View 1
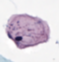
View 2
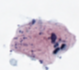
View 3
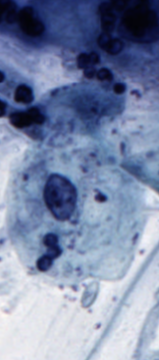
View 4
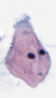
Cervical Pap test under the microscope.
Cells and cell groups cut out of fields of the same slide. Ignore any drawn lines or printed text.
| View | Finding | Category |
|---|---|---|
| 1 | superficial squamous cell(s) | normal cellular component |
| 2 | superficial squamous cell(s) | normal cellular component |
| 3 | intermediate squamous cell(s) | normal cellular component |
| 4 | superficial squamous cell(s) | normal cellular component |